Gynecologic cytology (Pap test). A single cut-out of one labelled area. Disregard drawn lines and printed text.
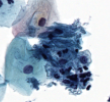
Finding: neutrophil(s)